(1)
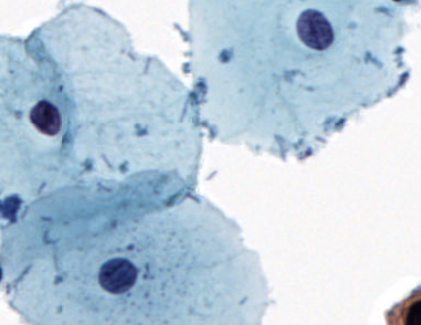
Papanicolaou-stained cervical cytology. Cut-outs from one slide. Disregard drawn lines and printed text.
{"finding": "intermediate squamous cell(s)", "category": "normal cellular component"}
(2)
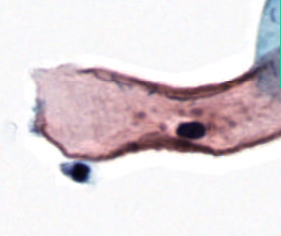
{"finding": "superficial squamous cell(s)", "category": "normal cellular component"}
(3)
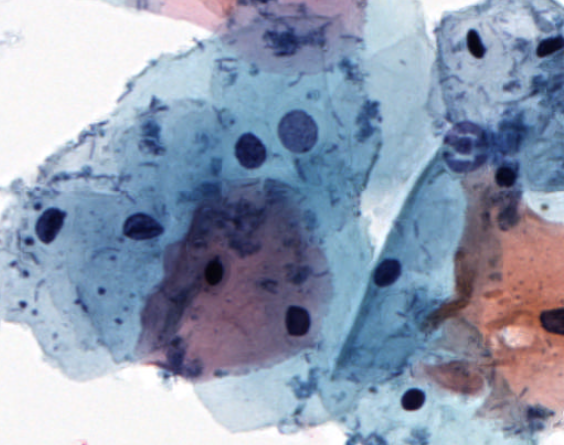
{"finding": "intermediate squamous cell(s)", "category": "normal cellular component"}
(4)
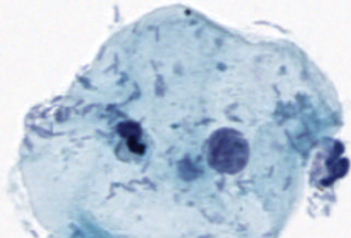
{"finding": "intermediate squamous cell(s)", "category": "normal cellular component"}
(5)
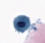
{"finding": "parabasal cell(s)", "category": "normal cellular component"}
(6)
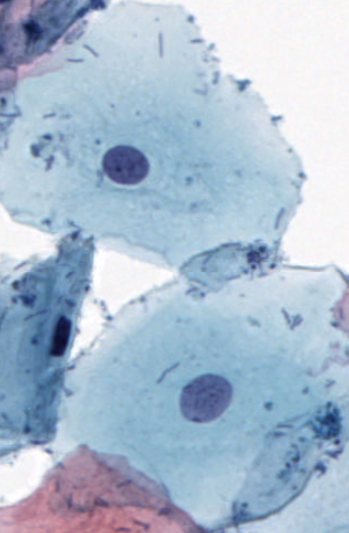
{"finding": "intermediate squamous cell(s)", "category": "normal cellular component"}
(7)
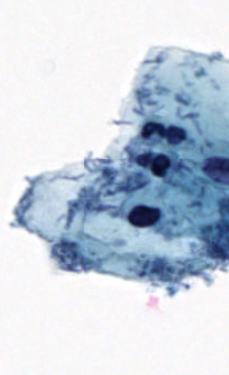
{"finding": "superficial squamous cell(s)", "category": "normal cellular component"}
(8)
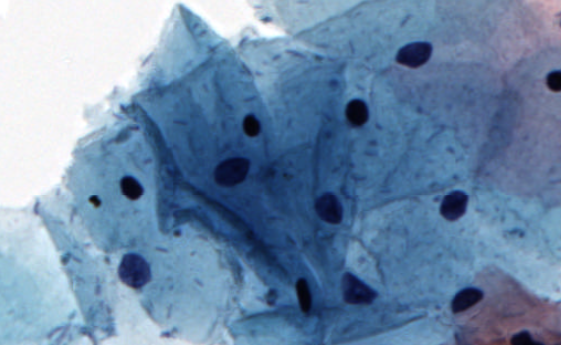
{"finding": "intermediate squamous cell(s)", "category": "normal cellular component"}